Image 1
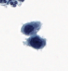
Pap test, light microscopy.
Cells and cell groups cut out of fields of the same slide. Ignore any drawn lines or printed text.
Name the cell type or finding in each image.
Read as high-grade squamous intraepithelial lesion (HSIL).
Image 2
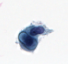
Read as ASC-H.
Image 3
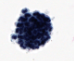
Endocervical cell(s). Category: normal cellular component.